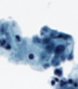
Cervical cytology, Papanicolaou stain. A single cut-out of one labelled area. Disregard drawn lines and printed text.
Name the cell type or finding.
Trichomonas vaginalis.